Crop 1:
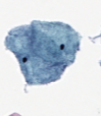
Cervical Pap test under the microscope.
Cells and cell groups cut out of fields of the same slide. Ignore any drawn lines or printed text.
Superficial squamous cell(s).
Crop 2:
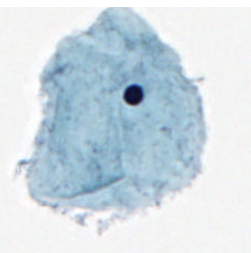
Read as superficial squamous cell(s).
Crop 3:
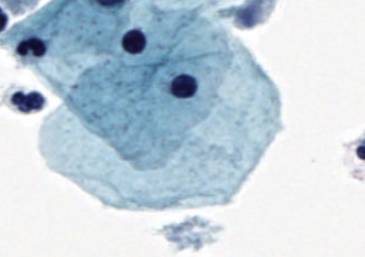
Read as intermediate squamous cell(s).
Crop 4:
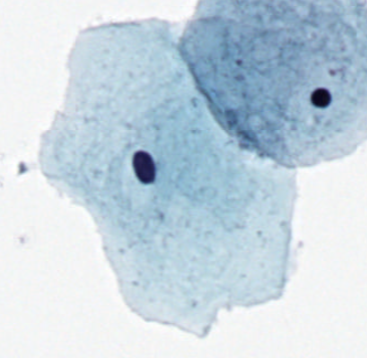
Superficial squamous cell(s). Category: normal cellular component.
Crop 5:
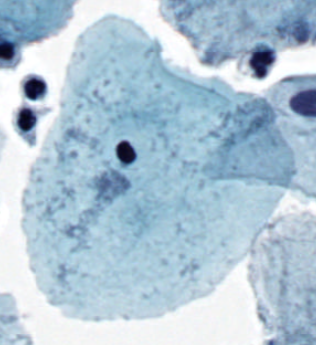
Read as superficial squamous cell(s).